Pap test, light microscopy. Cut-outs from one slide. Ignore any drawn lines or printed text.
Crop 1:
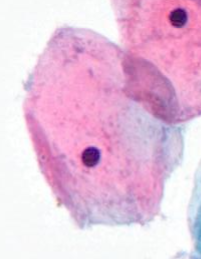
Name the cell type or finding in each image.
Read as superficial squamous cell(s).
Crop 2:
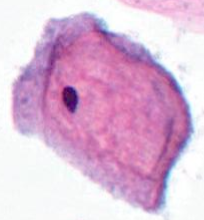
Read as superficial squamous cell(s).
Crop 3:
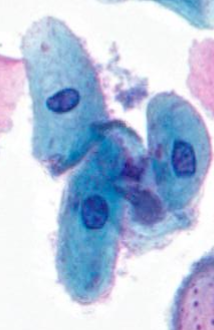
Read as squamous metaplasia.
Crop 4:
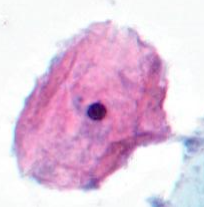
Superficial squamous cell(s). Category: normal cellular component.
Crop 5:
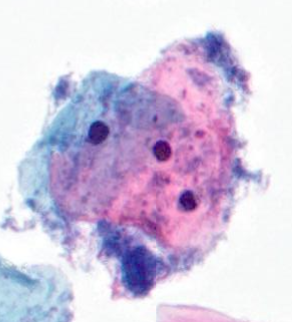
The finding here is shift in flora suggestive of bacterial vaginosis.